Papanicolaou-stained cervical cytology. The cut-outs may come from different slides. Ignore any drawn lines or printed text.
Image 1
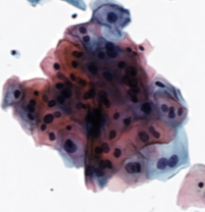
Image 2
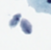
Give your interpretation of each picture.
Image 1: low-grade squamous intraepithelial lesion (LSIL)
Image 2: Trichomonas vaginalis